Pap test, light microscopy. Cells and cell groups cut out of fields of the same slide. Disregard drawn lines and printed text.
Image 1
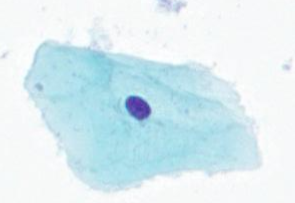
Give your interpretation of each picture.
Seen here: intermediate squamous cell(s) (category: normal cellular component).
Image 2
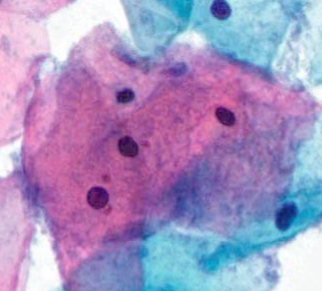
Seen here: superficial squamous cell(s) (category: normal cellular component).
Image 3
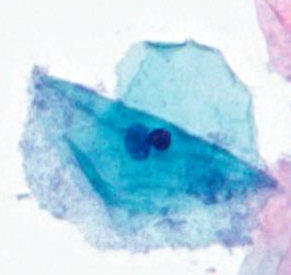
Read as intermediate squamous cell(s).
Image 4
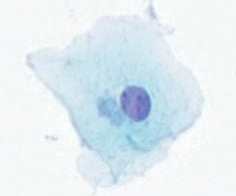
Interpretation: intermediate squamous cell(s).